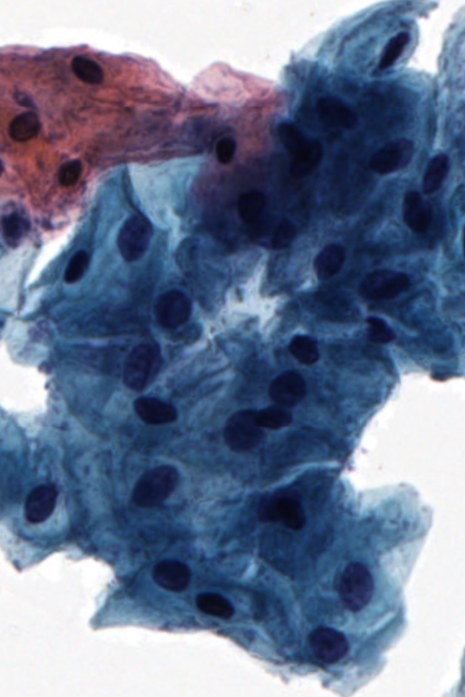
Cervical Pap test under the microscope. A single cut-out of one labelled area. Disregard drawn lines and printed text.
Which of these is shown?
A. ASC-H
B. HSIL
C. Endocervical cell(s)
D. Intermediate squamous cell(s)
D. Intermediate squamous cell(s)